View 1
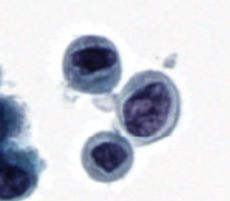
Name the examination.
Cervical cytology, Papanicolaou stain.
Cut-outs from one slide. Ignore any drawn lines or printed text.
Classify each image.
ASC-H.
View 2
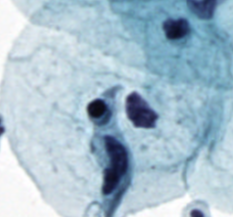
Superficial squamous cell(s).
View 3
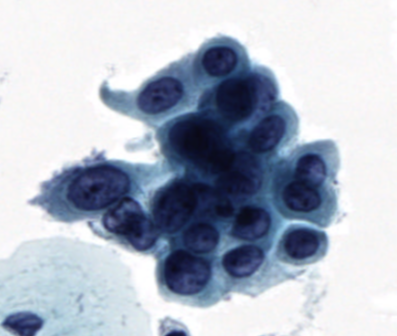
This shows ASC-H.